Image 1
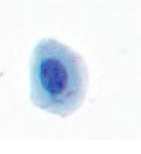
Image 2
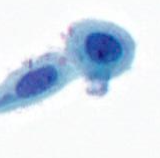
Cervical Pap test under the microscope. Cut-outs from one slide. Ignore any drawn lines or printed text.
Image 1: parabasal cell(s)
Image 2: parabasal cell(s)